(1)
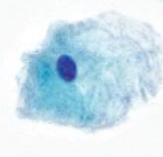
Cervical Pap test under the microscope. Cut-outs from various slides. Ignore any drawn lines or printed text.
Interpretation: intermediate squamous cell(s).
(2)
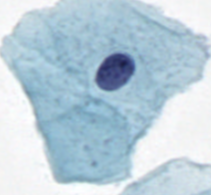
Intermediate squamous cell(s).
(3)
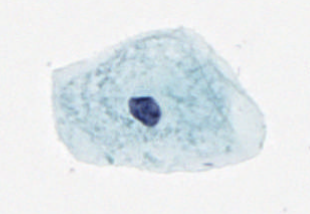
Interpretation: intermediate squamous cell(s).
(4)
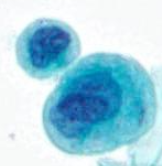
Interpretation: HSIL.
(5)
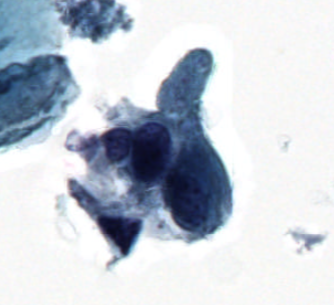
Atypical endocervical cells, favor neoplastic. Category: epithelial cell abnormality, glandular.
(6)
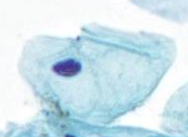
This shows intermediate squamous cell(s).
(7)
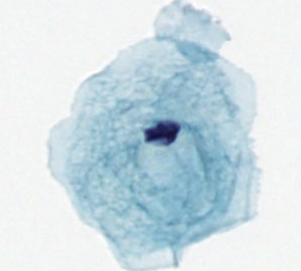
Superficial squamous cell(s).
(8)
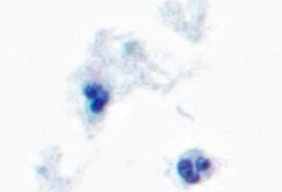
Interpretation: polymorphonuclear neutrophil(s).